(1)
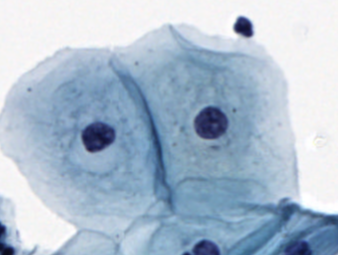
Cervical Pap test under the microscope.
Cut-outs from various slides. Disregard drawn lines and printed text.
Seen here: intermediate squamous cell(s) (category: normal cellular component).
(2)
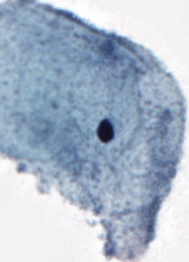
Interpretation: superficial squamous cell(s).
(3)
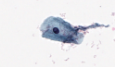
Seen here: intermediate squamous cell(s) (category: normal cellular component).
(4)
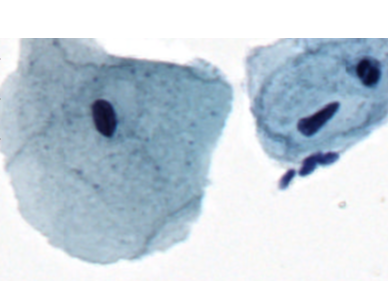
Interpretation: intermediate squamous cell(s).
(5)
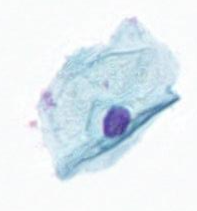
Interpretation: intermediate squamous cell(s).